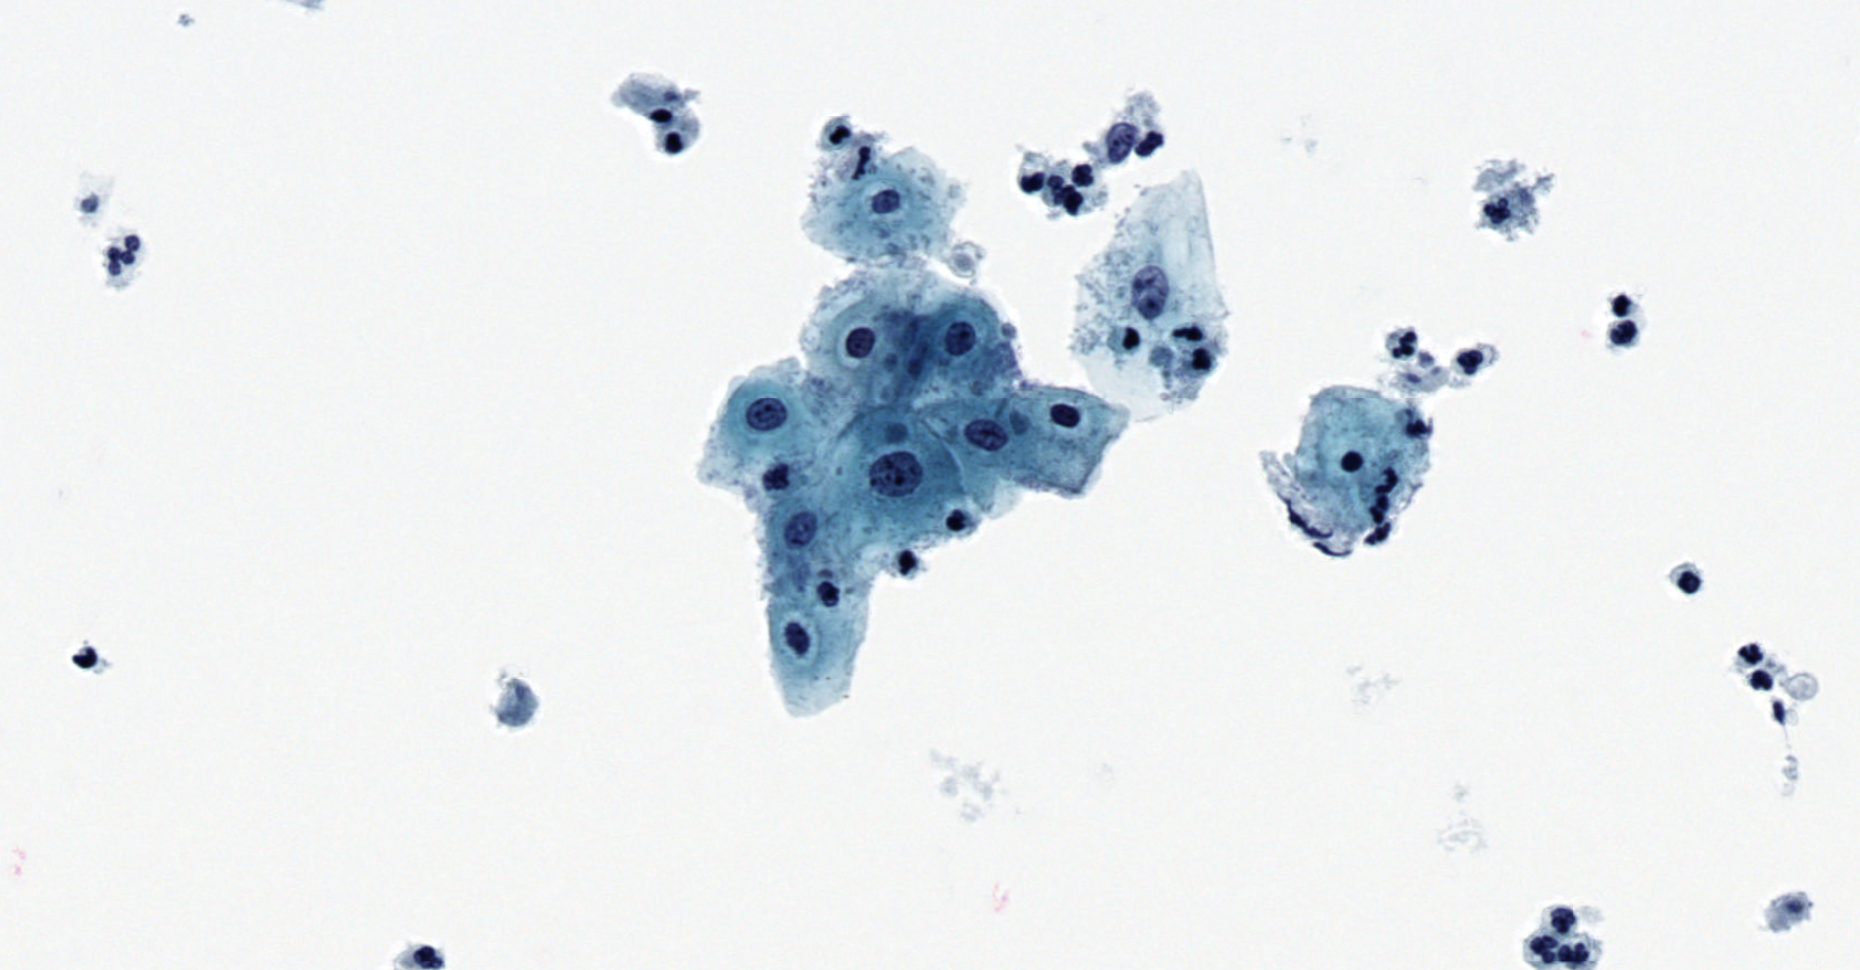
Cervical Pap test under the microscope.
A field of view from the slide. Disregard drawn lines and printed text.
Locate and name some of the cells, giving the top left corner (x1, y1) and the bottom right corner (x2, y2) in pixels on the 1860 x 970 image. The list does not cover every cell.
1. Intermediate squamous cell(s): x1=581, y1=176, x2=1193, y2=788
2. Superficial squamous cell(s): x1=1230, y1=294, x2=1576, y2=624